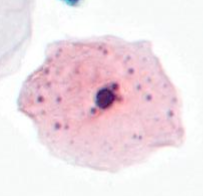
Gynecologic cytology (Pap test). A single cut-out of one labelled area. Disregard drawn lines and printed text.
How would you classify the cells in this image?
Interpretation: superficial squamous cell(s).